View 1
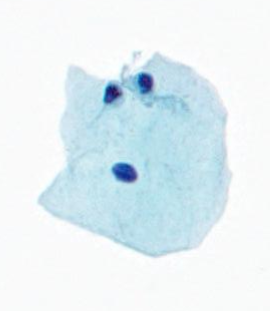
Pap test, light microscopy.
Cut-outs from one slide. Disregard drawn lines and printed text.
Superficial squamous cell(s).
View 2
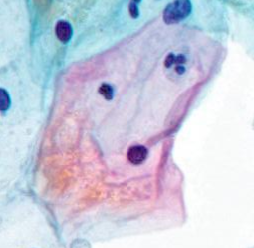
Superficial squamous cell(s). Category: normal cellular component.
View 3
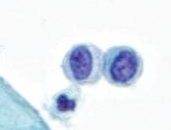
The finding here is high-grade squamous intraepithelial lesion (HSIL).
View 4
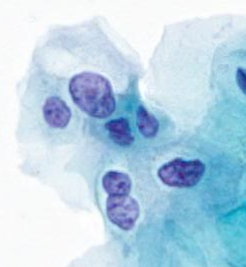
Interpretation: LSIL.